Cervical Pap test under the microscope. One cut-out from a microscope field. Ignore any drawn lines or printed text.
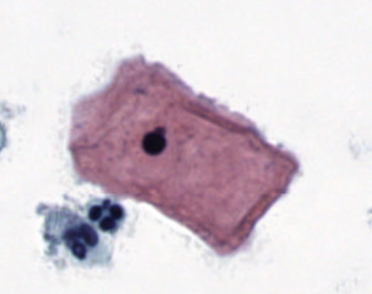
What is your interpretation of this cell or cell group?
This shows superficial squamous cell(s).